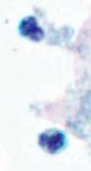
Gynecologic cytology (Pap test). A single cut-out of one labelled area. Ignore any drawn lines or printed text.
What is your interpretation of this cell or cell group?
Neutrophil(s).